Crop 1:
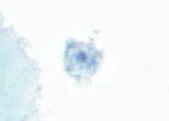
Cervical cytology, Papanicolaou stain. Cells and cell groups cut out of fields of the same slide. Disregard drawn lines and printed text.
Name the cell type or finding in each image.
Read as Trichomonas vaginalis.
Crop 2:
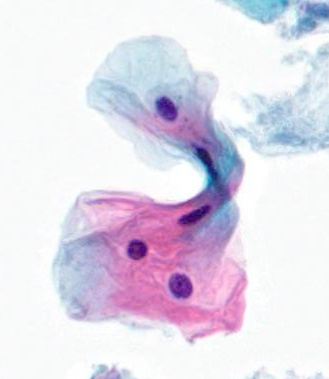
Interpretation: superficial squamous cell(s).
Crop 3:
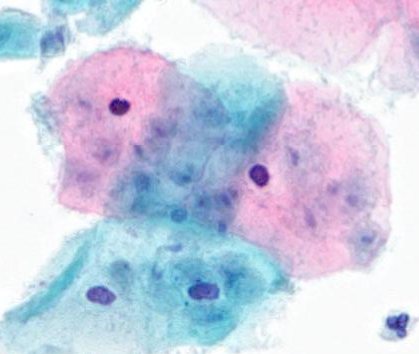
Read as Trichomonas vaginalis.
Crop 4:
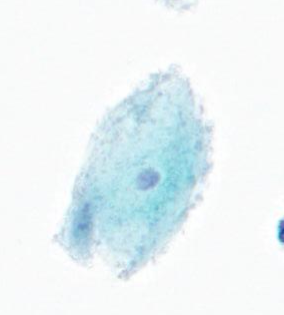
The finding here is shift in flora suggestive of bacterial vaginosis.
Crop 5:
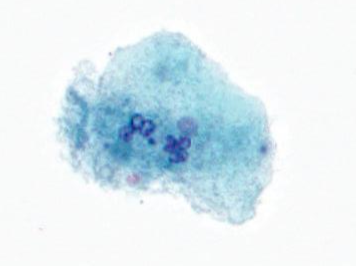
Read as Trichomonas vaginalis.
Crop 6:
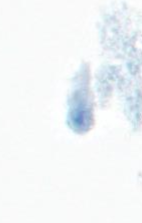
Trichomonas vaginalis.